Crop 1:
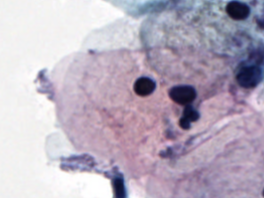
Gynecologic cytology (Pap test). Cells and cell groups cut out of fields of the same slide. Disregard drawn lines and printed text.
Finding: superficial squamous cell(s)
Category: normal cellular component
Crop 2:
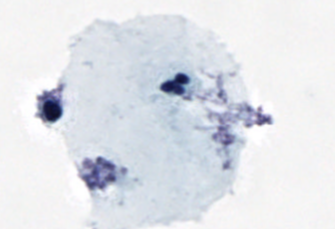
Finding: superficial squamous cell(s)
Category: normal cellular component
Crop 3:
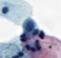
Finding: squamous metaplasia
Category: non-neoplastic finding
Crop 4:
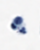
Finding: histiocyte(s)
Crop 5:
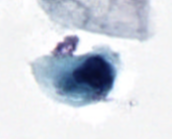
Finding: squamous metaplasia
Category: non-neoplastic finding